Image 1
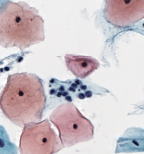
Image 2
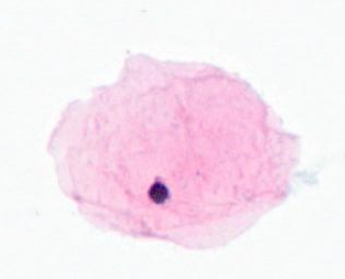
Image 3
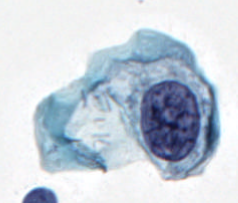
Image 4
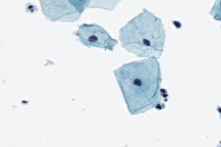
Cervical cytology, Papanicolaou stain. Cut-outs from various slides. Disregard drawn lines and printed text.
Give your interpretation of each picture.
Image 1: superficial squamous cell(s)
Image 2: superficial squamous cell(s)
Image 3: low-grade squamous intraepithelial lesion (LSIL)
Image 4: intermediate squamous cell(s)